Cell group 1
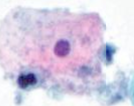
Cervical cytology, Papanicolaou stain.
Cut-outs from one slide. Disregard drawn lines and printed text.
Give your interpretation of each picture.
Superficial squamous cell(s).
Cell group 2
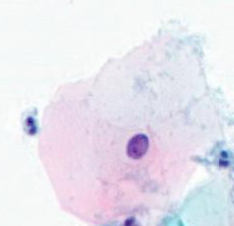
This shows superficial squamous cell(s).
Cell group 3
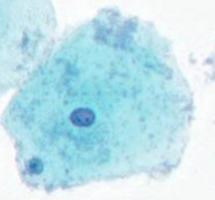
Read as intermediate squamous cell(s).
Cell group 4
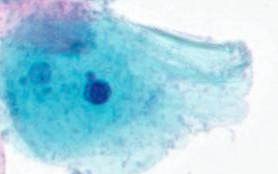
This shows intermediate squamous cell(s).
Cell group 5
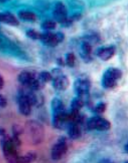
Read as neutrophil(s).